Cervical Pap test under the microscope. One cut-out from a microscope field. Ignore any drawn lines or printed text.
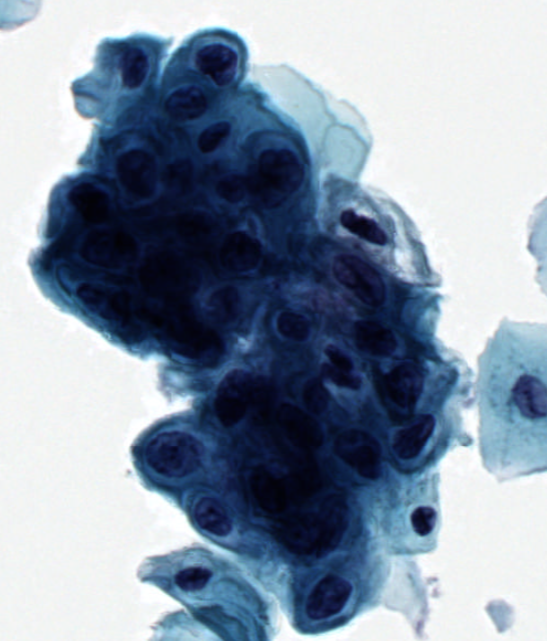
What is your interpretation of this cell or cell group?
Seen here: LSIL (category: epithelial cell abnormality, squamous).